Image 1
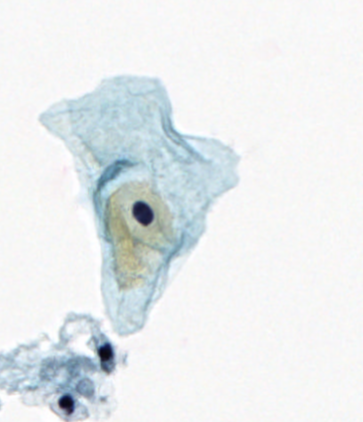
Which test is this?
Cervical cytology, Papanicolaou stain.
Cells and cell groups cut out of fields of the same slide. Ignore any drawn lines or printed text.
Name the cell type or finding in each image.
Superficial squamous cell(s). Category: normal cellular component.
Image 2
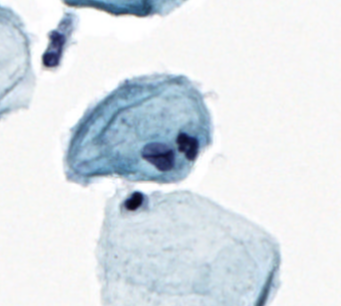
Seen here: intermediate squamous cell(s) (category: normal cellular component).